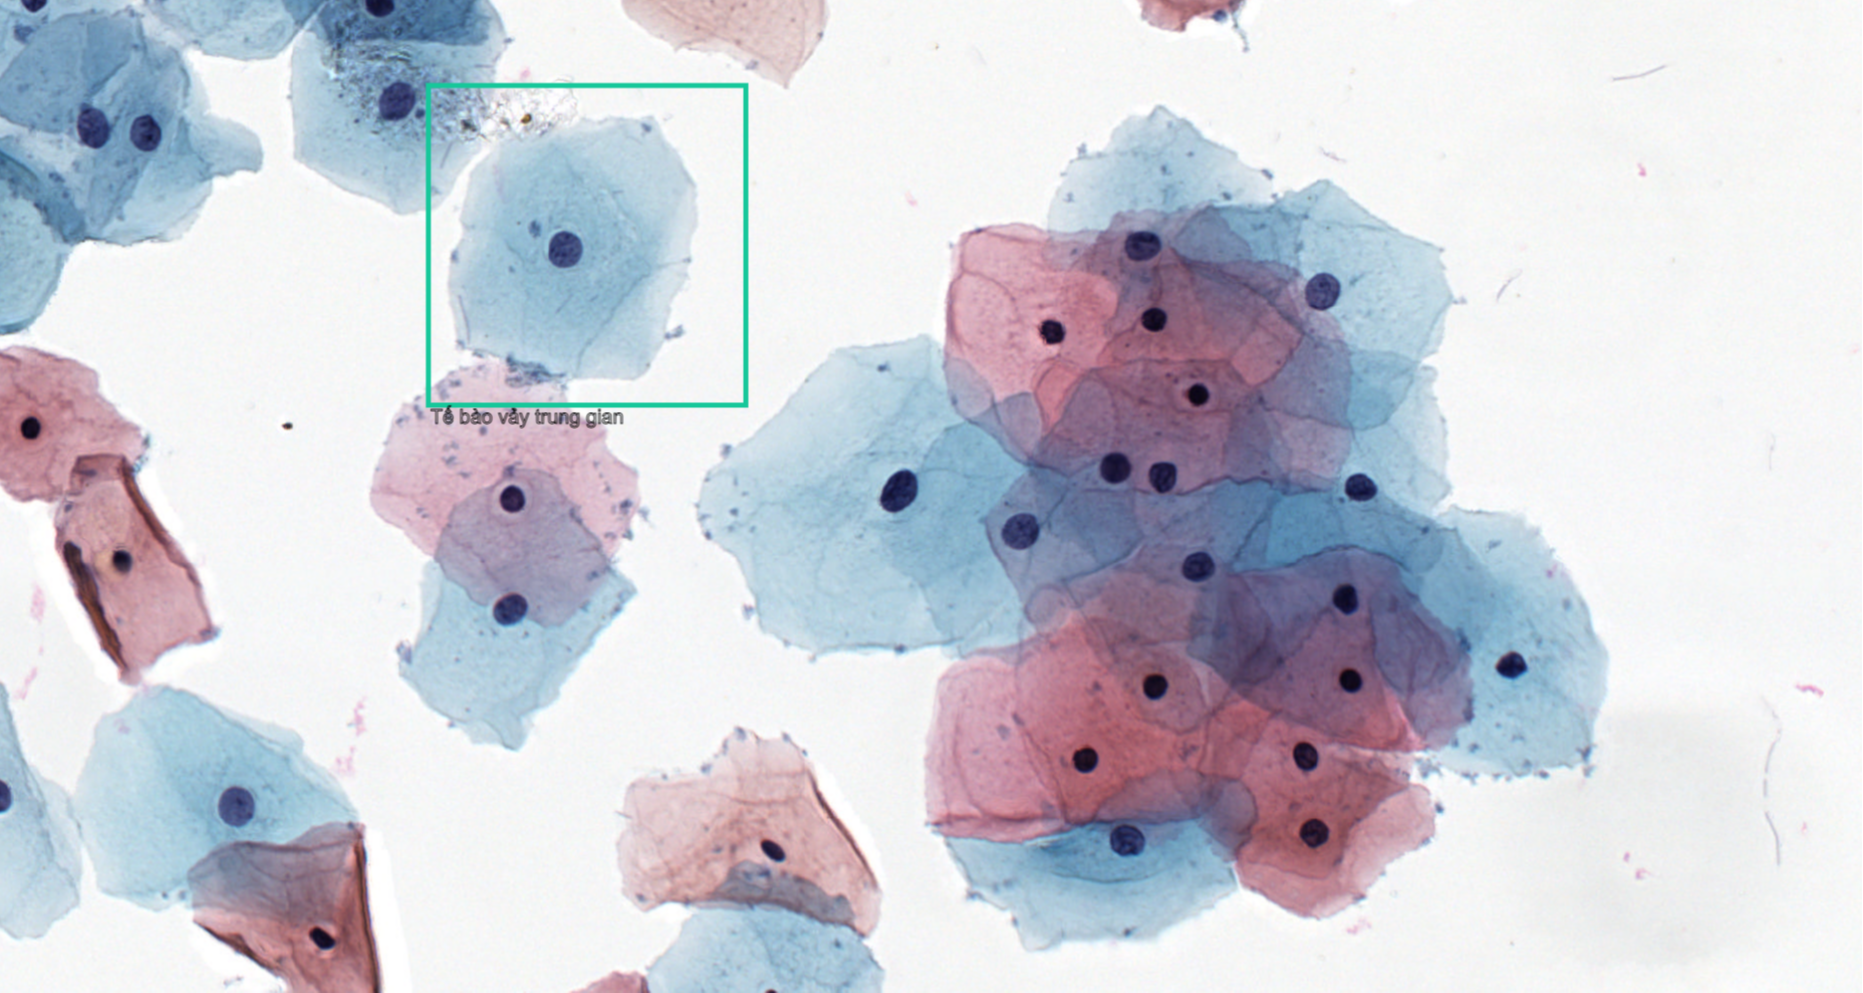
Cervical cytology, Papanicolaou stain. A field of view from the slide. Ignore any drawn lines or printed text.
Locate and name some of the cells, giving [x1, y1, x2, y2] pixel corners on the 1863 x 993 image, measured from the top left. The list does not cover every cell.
Intermediate squamous cell(s) at [6, 36, 273, 261]
Superficial squamous cell(s) at [33, 441, 243, 697]
Intermediate squamous cell(s) at [379, 467, 639, 760]
Intermediate squamous cell(s) at [429, 86, 746, 406]
Superficial squamous cell(s) at [587, 769, 908, 960]
Intermediate squamous cell(s) at [648, 329, 1064, 666]
Intermediate squamous cell(s) at [946, 778, 1333, 979]
Intermediate squamous cell(s) at [1167, 180, 1513, 449]
Intermediate squamous cell(s) at [1372, 498, 1648, 798]